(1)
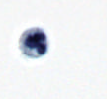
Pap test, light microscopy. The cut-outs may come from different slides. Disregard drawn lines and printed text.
Finding: neutrophil(s)
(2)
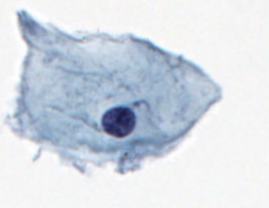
Finding: intermediate squamous cell(s)
Category: normal cellular component